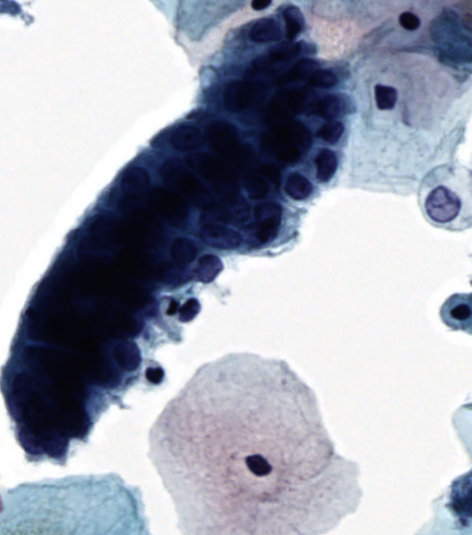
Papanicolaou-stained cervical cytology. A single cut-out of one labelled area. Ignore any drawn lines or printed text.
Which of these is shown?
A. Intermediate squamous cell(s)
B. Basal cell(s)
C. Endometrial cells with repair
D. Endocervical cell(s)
D. Endocervical cell(s)